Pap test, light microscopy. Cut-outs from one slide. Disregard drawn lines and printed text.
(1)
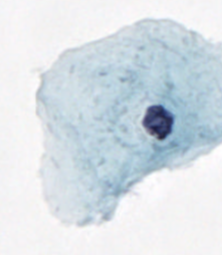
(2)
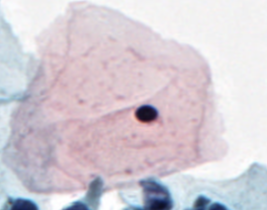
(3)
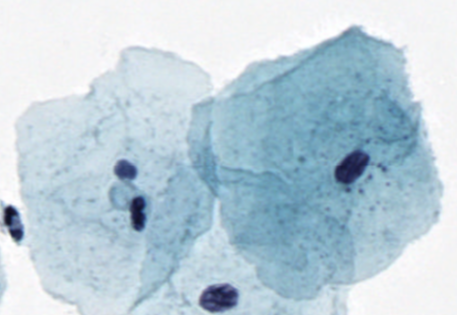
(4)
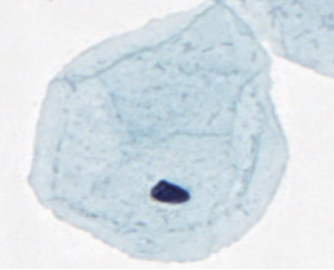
Image 1: intermediate squamous cell(s)
Image 2: superficial squamous cell(s)
Image 3: superficial squamous cell(s)
Image 4: superficial squamous cell(s)